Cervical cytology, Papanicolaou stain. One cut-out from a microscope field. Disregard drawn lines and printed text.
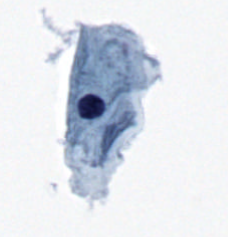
Interpretation: intermediate squamous cell(s).